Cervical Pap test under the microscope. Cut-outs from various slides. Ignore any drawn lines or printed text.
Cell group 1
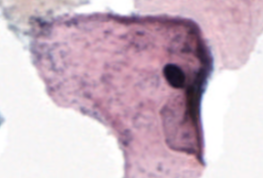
Read as superficial squamous cell(s).
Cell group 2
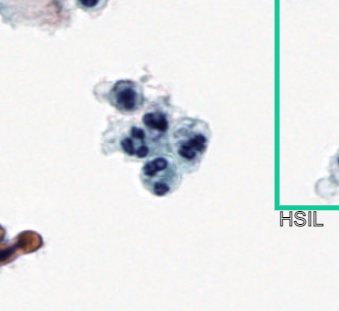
Interpretation: neutrophil(s).
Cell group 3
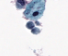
This shows Trichomonas vaginalis.
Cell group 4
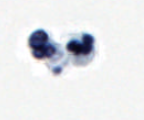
Interpretation: neutrophil(s).